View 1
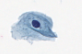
Cervical Pap test under the microscope.
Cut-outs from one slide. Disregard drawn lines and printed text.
The finding here is intermediate squamous cell(s).
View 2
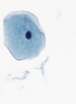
Intermediate squamous cell(s). Category: normal cellular component.
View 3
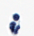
Neutrophil(s).